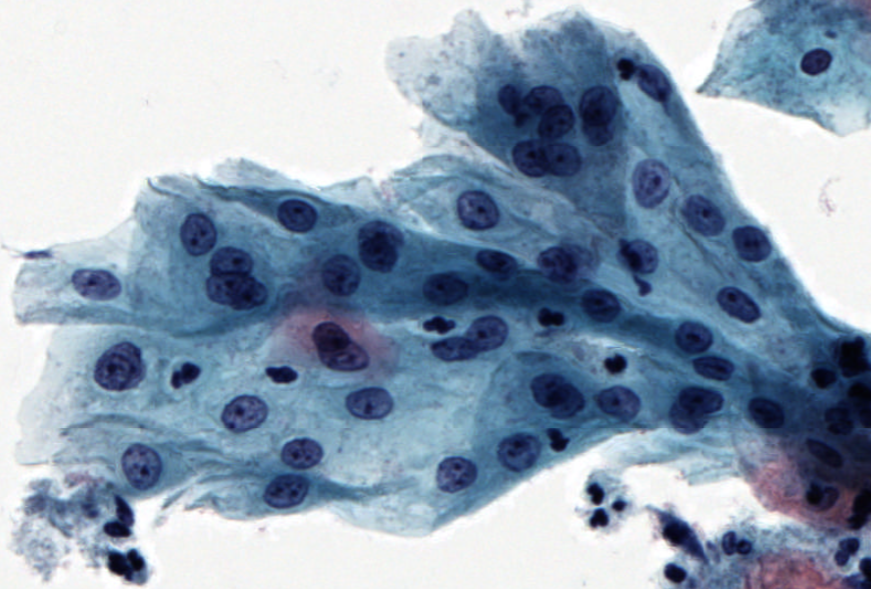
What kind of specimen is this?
Cervical Pap test under the microscope.
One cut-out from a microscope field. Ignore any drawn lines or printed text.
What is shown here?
Seen here: parabasal cell(s) (category: normal cellular component).